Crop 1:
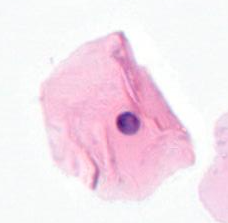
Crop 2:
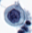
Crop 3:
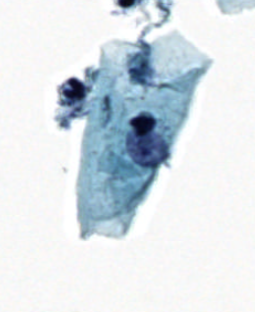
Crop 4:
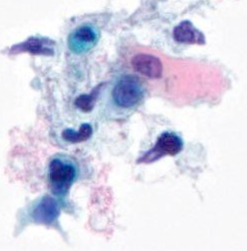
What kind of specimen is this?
Cervical Pap test under the microscope.
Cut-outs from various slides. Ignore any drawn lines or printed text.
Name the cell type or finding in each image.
Crop 1: superficial squamous cell(s)
Crop 2: high-grade squamous intraepithelial lesion (HSIL)
Crop 3: intermediate squamous cell(s)
Crop 4: squamous cell carcinoma